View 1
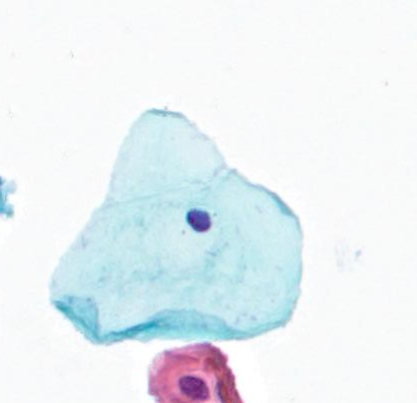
Pap test, light microscopy.
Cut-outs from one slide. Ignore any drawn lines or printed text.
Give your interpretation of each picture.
The finding here is superficial squamous cell(s).
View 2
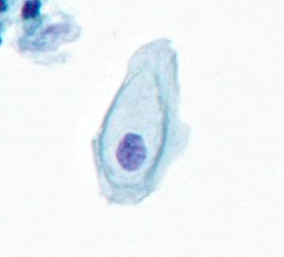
Seen here: low-grade squamous intraepithelial lesion (LSIL) (category: epithelial cell abnormality, squamous).
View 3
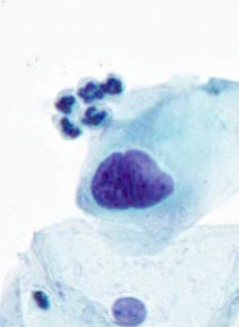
Low-grade squamous intraepithelial lesion (LSIL). Category: epithelial cell abnormality, squamous.
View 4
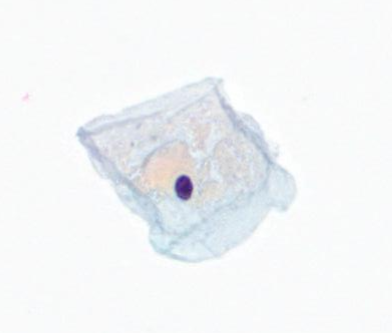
The finding here is superficial squamous cell(s).
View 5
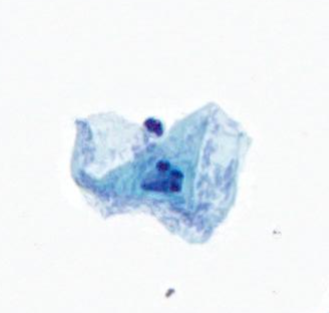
This shows superficial squamous cell(s).
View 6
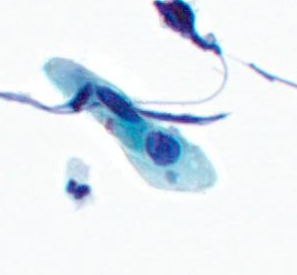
Interpretation: low-grade squamous intraepithelial lesion (LSIL).